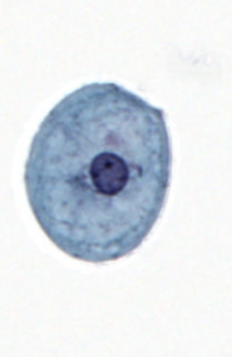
Gynecologic cytology (Pap test).
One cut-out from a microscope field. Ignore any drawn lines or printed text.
Finding: intermediate squamous cell(s)
Category: normal cellular component